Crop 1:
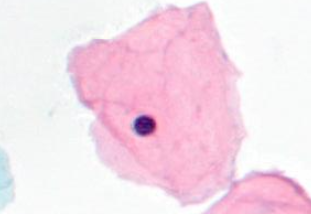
Cervical Pap test under the microscope.
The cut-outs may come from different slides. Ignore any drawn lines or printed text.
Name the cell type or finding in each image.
Interpretation: superficial squamous cell(s).
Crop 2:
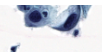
Read as HSIL.
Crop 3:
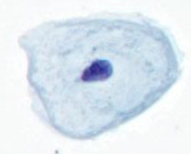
Intermediate squamous cell(s). Category: normal cellular component.
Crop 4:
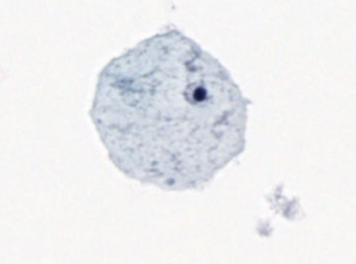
Seen here: superficial squamous cell(s) (category: normal cellular component).
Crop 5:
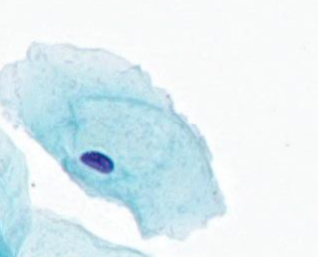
The finding here is intermediate squamous cell(s).
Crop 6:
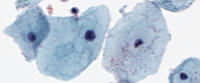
This shows intermediate squamous cell(s).
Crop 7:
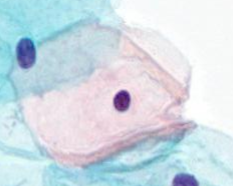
This shows superficial squamous cell(s).
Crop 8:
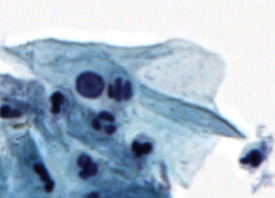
This shows intermediate squamous cell(s).